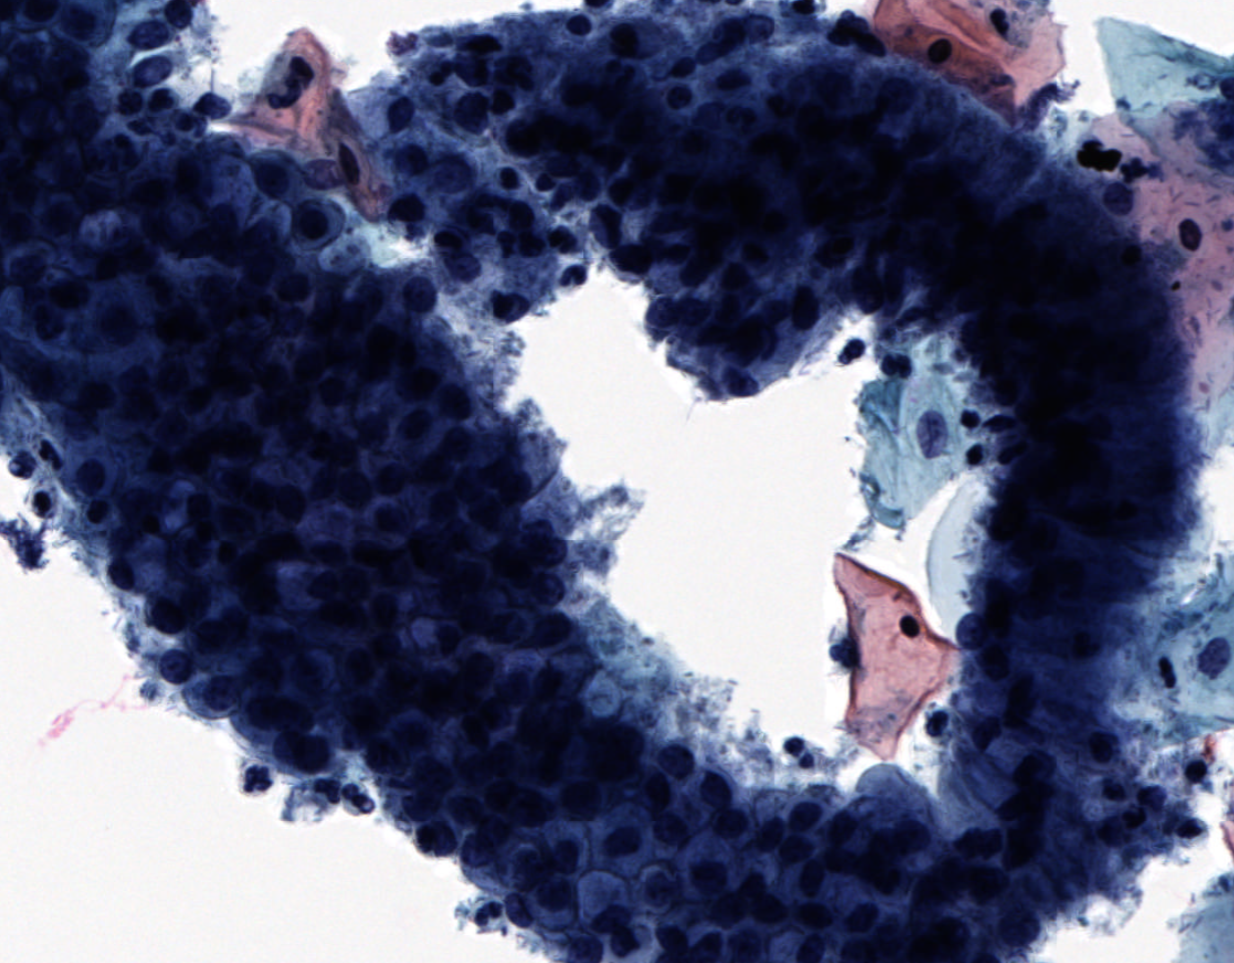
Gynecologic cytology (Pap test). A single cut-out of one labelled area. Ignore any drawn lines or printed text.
Interpretation: endocervical cell(s).